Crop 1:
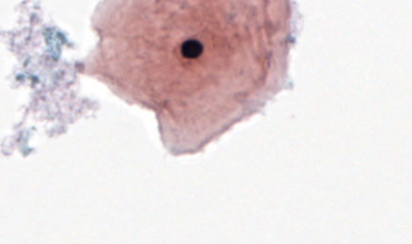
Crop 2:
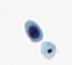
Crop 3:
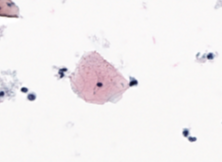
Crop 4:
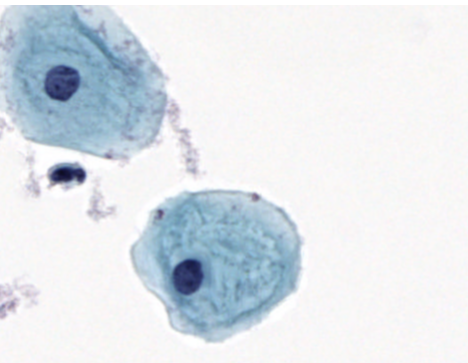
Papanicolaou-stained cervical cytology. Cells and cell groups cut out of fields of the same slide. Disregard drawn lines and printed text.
Crop 1: superficial squamous cell(s)
Crop 2: HSIL
Crop 3: superficial squamous cell(s)
Crop 4: intermediate squamous cell(s)